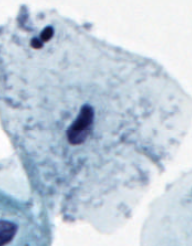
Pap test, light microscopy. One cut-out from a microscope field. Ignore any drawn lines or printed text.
{"finding": "superficial squamous cell(s)", "category": "normal cellular component"}